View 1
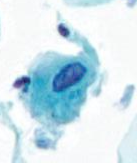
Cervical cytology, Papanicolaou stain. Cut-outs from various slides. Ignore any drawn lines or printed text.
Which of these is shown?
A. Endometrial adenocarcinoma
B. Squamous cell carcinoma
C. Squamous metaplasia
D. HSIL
C. Squamous metaplasia
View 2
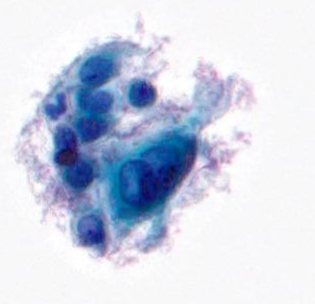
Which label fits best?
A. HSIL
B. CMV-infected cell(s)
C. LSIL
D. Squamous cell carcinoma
A. HSIL
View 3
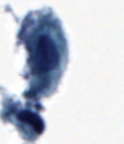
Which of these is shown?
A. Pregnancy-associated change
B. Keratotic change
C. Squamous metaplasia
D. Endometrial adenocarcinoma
C. Squamous metaplasia